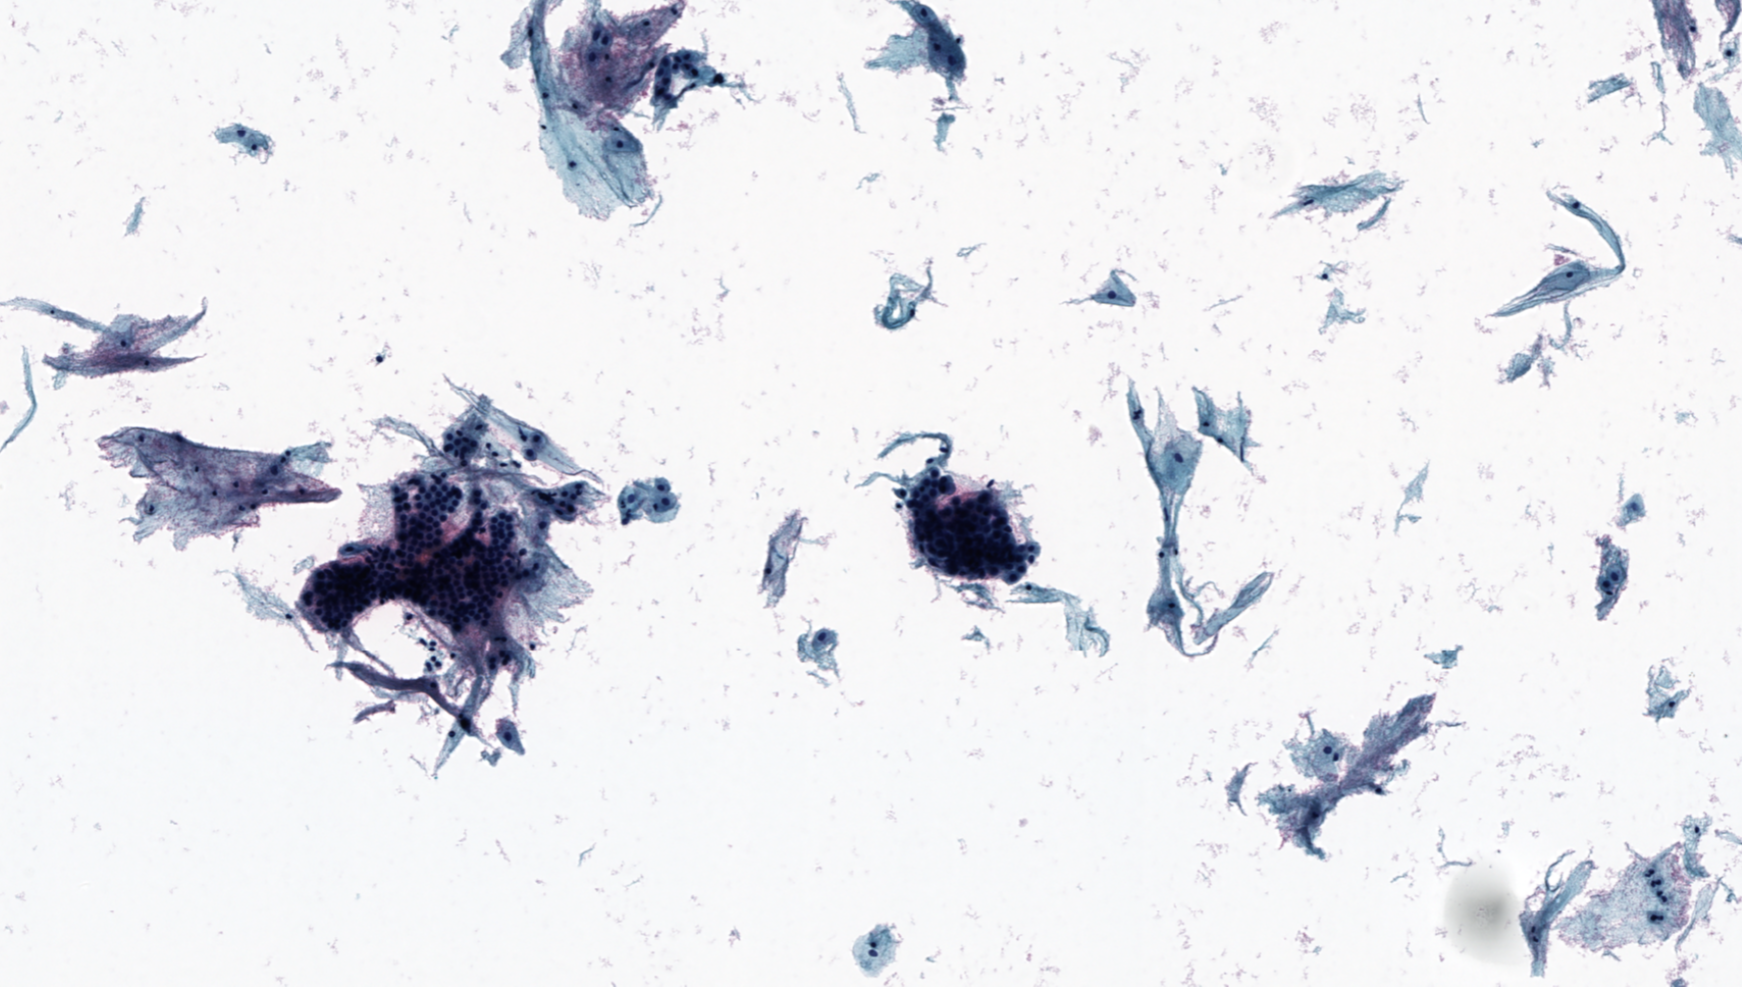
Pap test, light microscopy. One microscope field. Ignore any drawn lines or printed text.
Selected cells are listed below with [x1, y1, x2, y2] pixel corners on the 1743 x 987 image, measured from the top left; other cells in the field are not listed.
- [287, 460, 561, 662]: endocervical cell(s)
- [895, 472, 1046, 597]: endocervical cell(s)